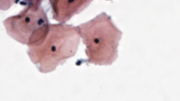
Cervical Pap test under the microscope.
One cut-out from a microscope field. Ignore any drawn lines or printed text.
Read as superficial squamous cell(s).